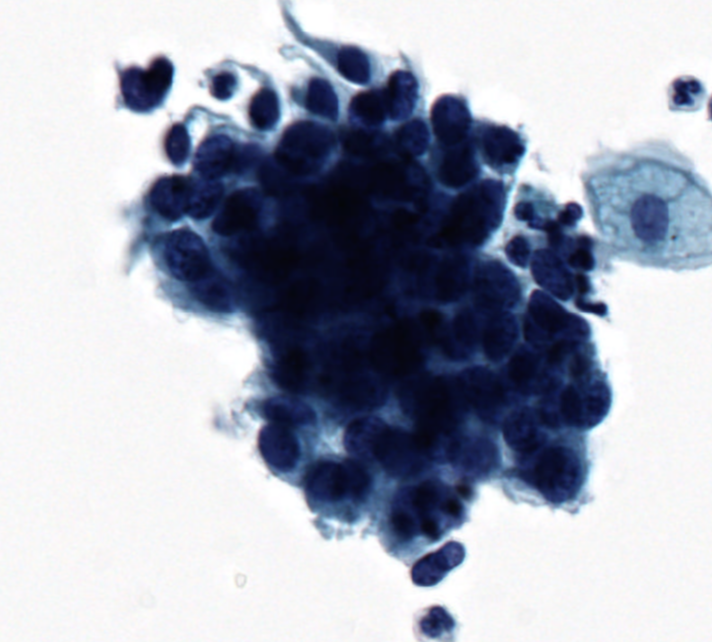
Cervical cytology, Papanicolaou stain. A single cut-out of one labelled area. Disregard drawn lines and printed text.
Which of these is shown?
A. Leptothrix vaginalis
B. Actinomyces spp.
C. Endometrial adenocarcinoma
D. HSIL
D. HSIL